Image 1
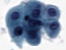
Papanicolaou-stained cervical cytology.
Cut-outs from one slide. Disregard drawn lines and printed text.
Finding: squamous metaplasia
Category: non-neoplastic finding
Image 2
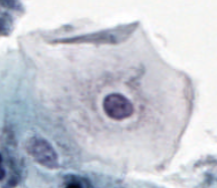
Finding: squamous cell(s) with a perinuclear halo
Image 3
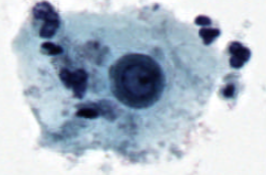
Finding: parabasal cell(s)
Category: normal cellular component
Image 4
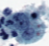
Finding: ASC-US
Category: epithelial cell abnormality, squamous
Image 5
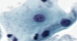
Finding: squamous cell(s) with repair
Category: non-neoplastic finding
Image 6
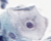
Finding: squamous cell(s) with a perinuclear halo